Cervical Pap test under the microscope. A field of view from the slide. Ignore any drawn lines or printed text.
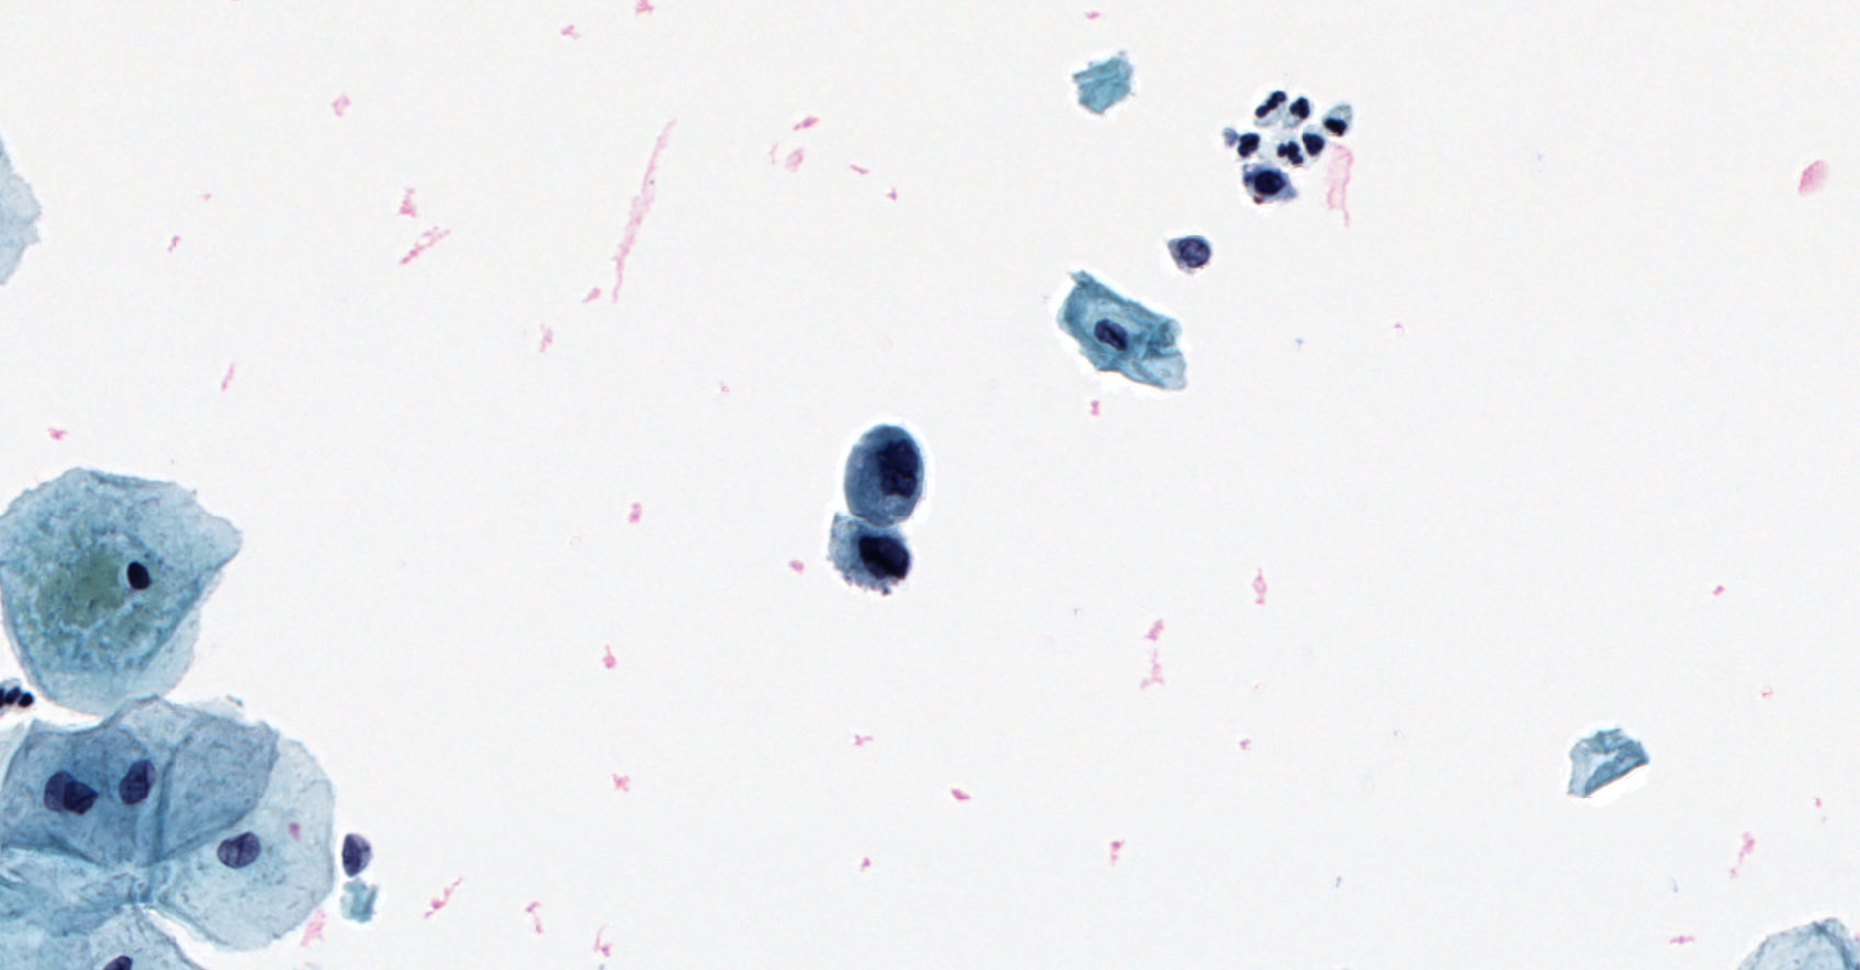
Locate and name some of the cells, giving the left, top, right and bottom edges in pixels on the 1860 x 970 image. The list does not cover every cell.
- left=0, top=377, right=323, bottom=735: pregnancy-associated change
- left=752, top=403, right=1106, bottom=659: HSIL
- left=1042, top=230, right=1222, bottom=477: intermediate squamous cell(s)